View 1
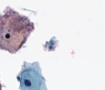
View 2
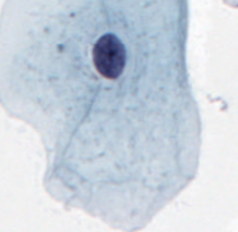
Papanicolaou-stained cervical cytology.
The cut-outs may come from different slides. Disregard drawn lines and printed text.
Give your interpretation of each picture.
View 1: Trichomonas vaginalis
View 2: intermediate squamous cell(s)